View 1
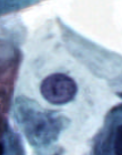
Cervical cytology, Papanicolaou stain.
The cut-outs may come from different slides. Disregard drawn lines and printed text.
Finding: intermediate squamous cell(s)
Category: normal cellular component
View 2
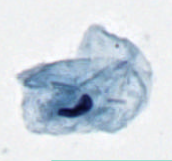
Finding: squamous cell(s) with repair
Category: non-neoplastic finding
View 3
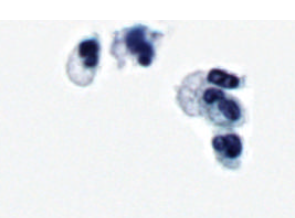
Finding: neutrophil(s)
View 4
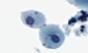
Finding: squamous metaplasia
Category: non-neoplastic finding
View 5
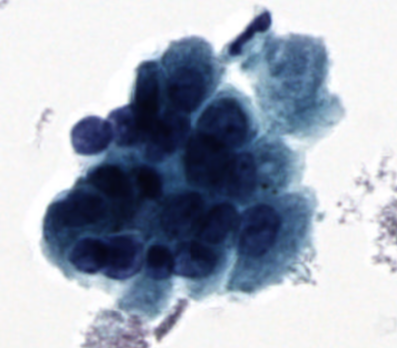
Finding: ASC-H
Category: epithelial cell abnormality, squamous